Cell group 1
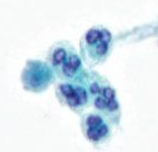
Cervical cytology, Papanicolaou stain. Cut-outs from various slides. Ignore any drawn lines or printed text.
This shows polymorphonuclear neutrophil(s).
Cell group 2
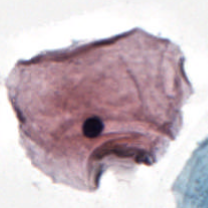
The finding here is superficial squamous cell(s).
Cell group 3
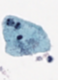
Superficial squamous cell(s). Category: normal cellular component.
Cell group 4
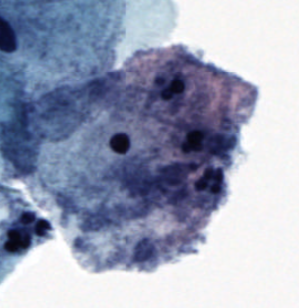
Read as shift in flora suggestive of bacterial vaginosis.
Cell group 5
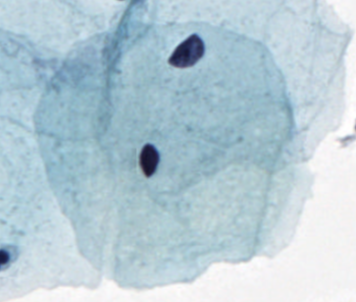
Read as superficial squamous cell(s).